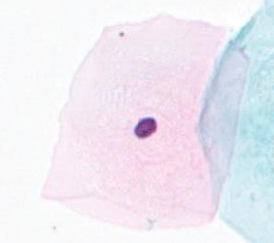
Cervical Pap test under the microscope.
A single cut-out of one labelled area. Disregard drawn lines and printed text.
Superficial squamous cell(s).